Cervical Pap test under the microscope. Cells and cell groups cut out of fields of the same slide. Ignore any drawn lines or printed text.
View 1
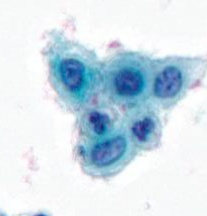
Read as HSIL.
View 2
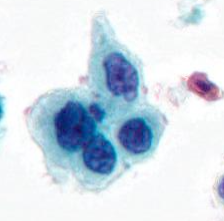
Read as HSIL.
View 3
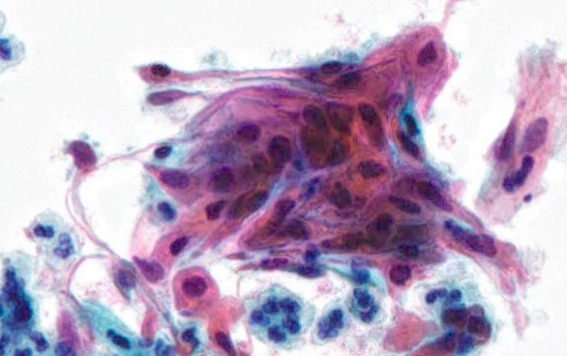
Seen here: squamous cell carcinoma (SCC) (category: epithelial cell abnormality, squamous).
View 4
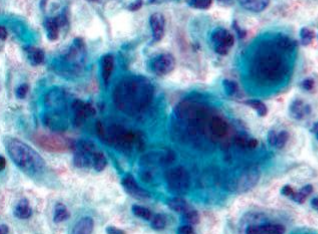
Read as squamous cell carcinoma (SCC).
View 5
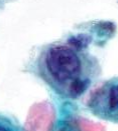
Squamous cell carcinoma (SCC).